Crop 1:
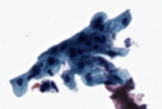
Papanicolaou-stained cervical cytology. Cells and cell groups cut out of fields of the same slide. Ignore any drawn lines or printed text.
Squamous metaplasia.
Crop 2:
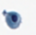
Interpretation: squamous metaplasia.